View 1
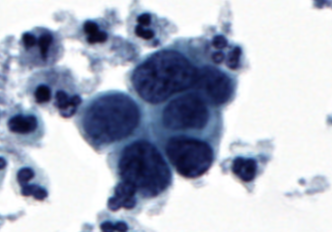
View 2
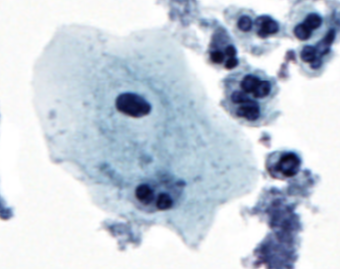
Papanicolaou-stained cervical cytology.
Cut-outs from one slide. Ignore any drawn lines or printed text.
View 1: high-grade squamous intraepithelial lesion (HSIL)
View 2: superficial squamous cell(s)